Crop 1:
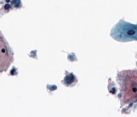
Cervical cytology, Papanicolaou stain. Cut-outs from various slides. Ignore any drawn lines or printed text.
Finding: Trichomonas vaginalis
Category: organism
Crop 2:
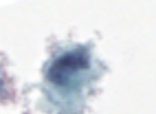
Finding: Trichomonas vaginalis
Category: organism
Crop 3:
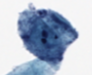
Finding: Gardnerella vaginalis
Category: organism
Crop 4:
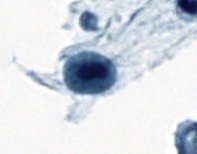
Finding: parabasal cell(s)
Category: normal cellular component
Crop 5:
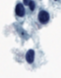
Finding: high-grade squamous intraepithelial lesion (HSIL)
Category: epithelial cell abnormality, squamous